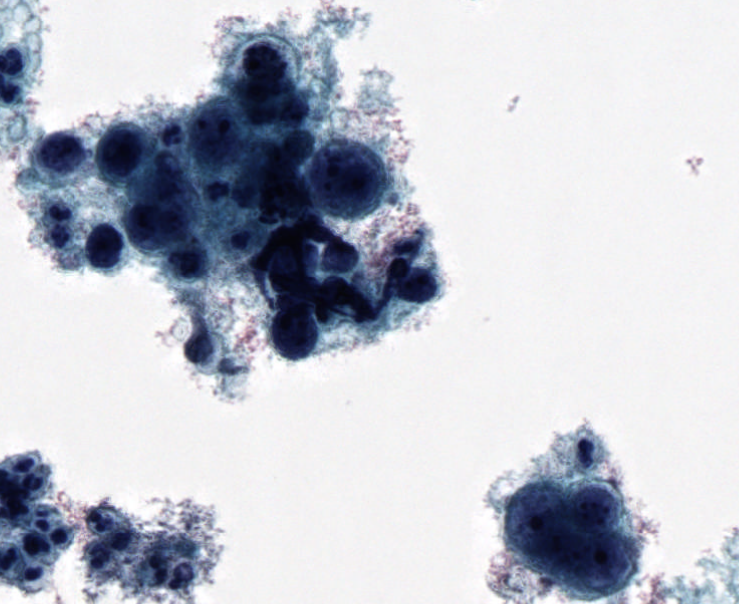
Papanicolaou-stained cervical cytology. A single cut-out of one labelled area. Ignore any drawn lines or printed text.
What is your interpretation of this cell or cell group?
Adenocarcinoma, NOS. Category: epithelial cell abnormality, glandular.